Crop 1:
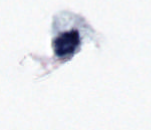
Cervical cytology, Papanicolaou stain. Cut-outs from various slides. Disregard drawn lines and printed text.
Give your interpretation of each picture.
This shows neutrophil(s).
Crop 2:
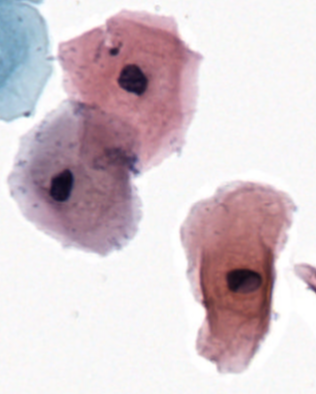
Interpretation: superficial squamous cell(s).
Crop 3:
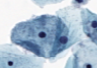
Shift in flora suggestive of bacterial vaginosis.